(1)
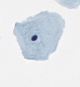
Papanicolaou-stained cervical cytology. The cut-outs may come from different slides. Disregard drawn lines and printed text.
The finding here is superficial squamous cell(s).
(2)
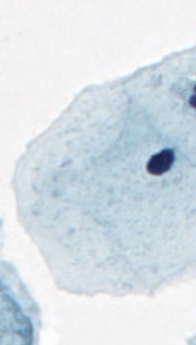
Superficial squamous cell(s).